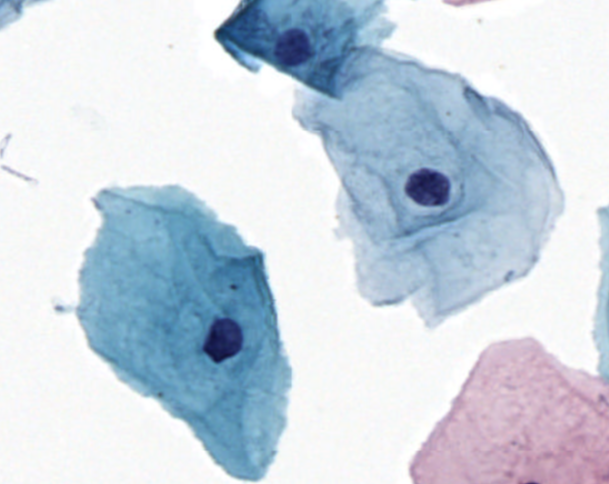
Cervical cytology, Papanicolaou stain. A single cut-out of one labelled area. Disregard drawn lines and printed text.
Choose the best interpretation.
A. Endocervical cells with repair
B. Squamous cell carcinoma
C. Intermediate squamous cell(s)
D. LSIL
C. Intermediate squamous cell(s)